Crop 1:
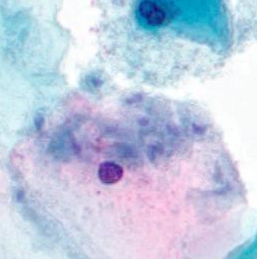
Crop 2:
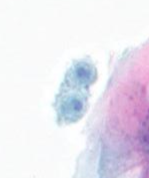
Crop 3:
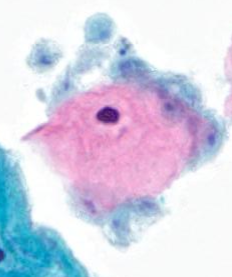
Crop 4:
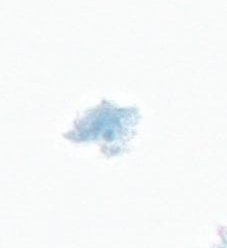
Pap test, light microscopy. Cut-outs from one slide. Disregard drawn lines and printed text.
Crop 1: Trichomonas vaginalis
Crop 2: Trichomonas vaginalis
Crop 3: Trichomonas vaginalis
Crop 4: Trichomonas vaginalis